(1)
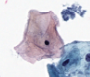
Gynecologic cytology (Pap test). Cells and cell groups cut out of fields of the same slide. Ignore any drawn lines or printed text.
Superficial squamous cell(s). Category: normal cellular component.
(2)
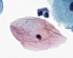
The finding here is superficial squamous cell(s).